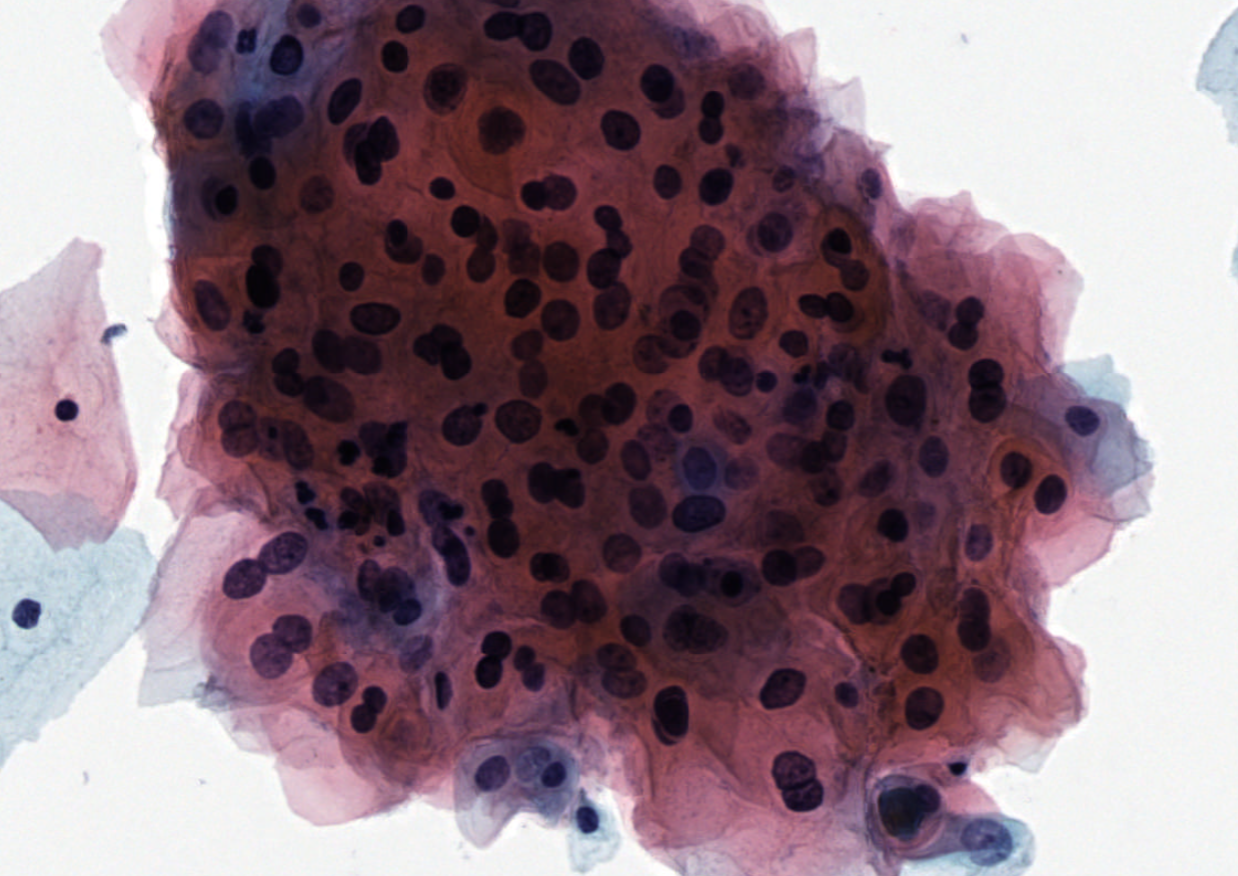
Cervical Pap test under the microscope.
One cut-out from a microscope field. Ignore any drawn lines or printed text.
LSIL. Category: epithelial cell abnormality, squamous.